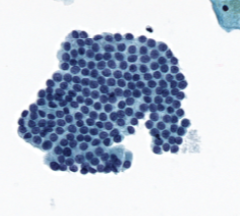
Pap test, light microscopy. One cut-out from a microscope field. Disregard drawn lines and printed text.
Endocervical glandular cell(s).